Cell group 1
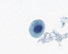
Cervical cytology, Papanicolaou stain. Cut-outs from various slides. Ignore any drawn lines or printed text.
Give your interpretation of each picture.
Seen here: parabasal cell(s) (category: normal cellular component).
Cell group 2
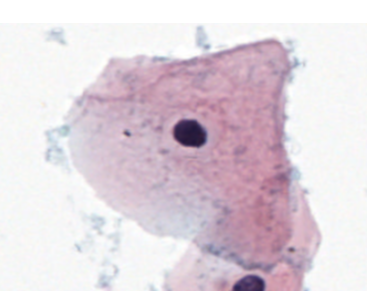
This shows superficial squamous cell(s).
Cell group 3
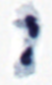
Neutrophil(s).
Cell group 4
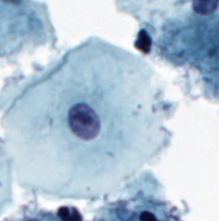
Intermediate squamous cell(s).
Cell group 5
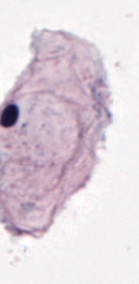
Seen here: superficial squamous cell(s) (category: normal cellular component).